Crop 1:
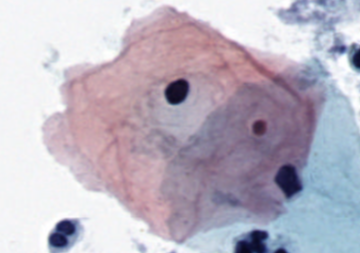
Pap test, light microscopy.
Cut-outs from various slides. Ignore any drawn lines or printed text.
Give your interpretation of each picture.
This shows superficial squamous cell(s).
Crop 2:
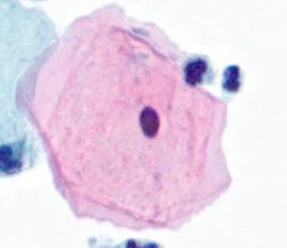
Interpretation: superficial squamous cell(s).
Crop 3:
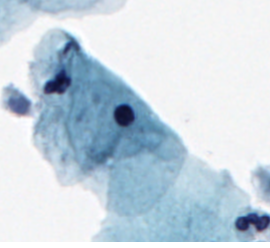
Interpretation: intermediate squamous cell(s).
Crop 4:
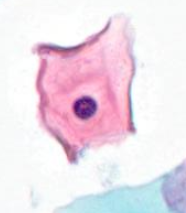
Squamous cell(s) with a perinuclear halo.
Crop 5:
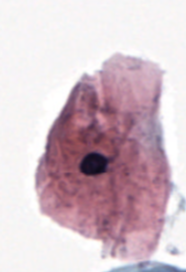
Superficial squamous cell(s). Category: normal cellular component.